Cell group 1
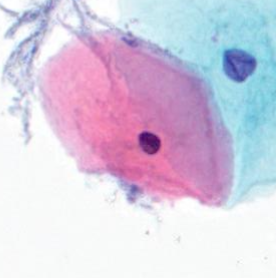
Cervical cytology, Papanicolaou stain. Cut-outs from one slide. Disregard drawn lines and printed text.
Finding: superficial squamous cell(s)
Category: normal cellular component
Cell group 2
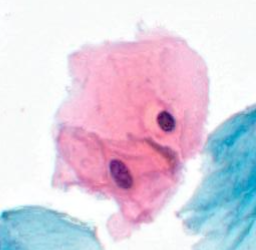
Finding: superficial squamous cell(s)
Category: normal cellular component
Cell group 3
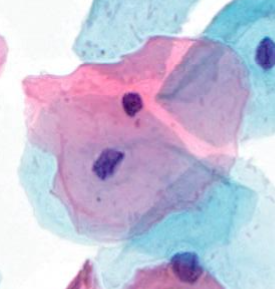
Finding: superficial squamous cell(s)
Category: normal cellular component
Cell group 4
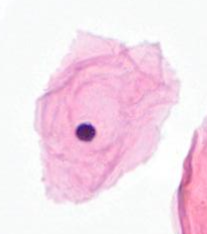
Finding: superficial squamous cell(s)
Category: normal cellular component
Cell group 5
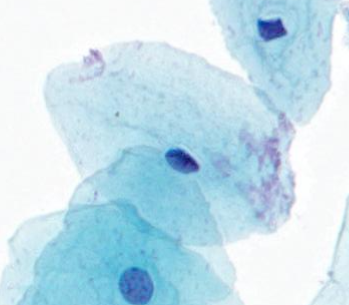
Finding: intermediate squamous cell(s)
Category: normal cellular component